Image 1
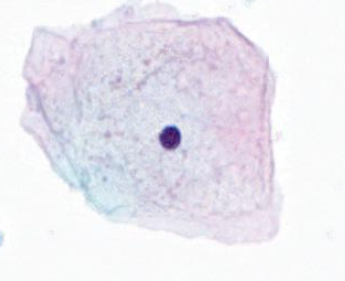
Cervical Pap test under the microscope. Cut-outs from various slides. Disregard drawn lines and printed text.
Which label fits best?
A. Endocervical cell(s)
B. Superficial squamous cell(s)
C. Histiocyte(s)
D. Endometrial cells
B. Superficial squamous cell(s)
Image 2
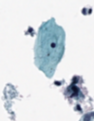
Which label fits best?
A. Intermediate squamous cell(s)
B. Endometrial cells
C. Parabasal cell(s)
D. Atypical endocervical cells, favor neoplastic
A. Intermediate squamous cell(s)
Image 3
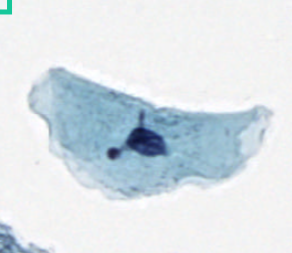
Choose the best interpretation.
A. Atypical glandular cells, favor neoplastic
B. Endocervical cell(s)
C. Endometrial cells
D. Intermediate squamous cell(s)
D. Intermediate squamous cell(s)